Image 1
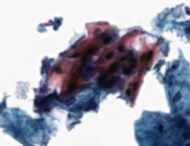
Papanicolaou-stained cervical cytology.
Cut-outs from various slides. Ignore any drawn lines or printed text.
Keratotic change.
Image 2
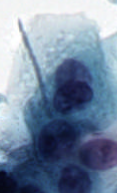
Fungal organisms morphologically consistent with Candida spp. Category: organism.
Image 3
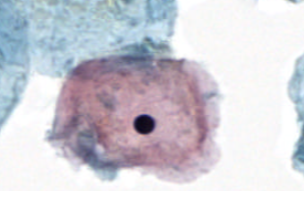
The finding here is superficial squamous cell(s).
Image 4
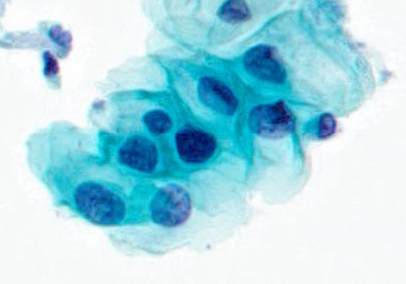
Read as LSIL.
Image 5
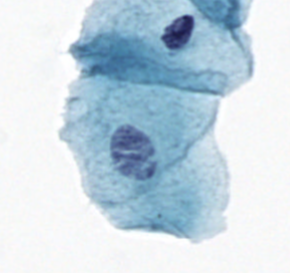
This shows atypical squamous cells of undetermined significance (ASC-US).